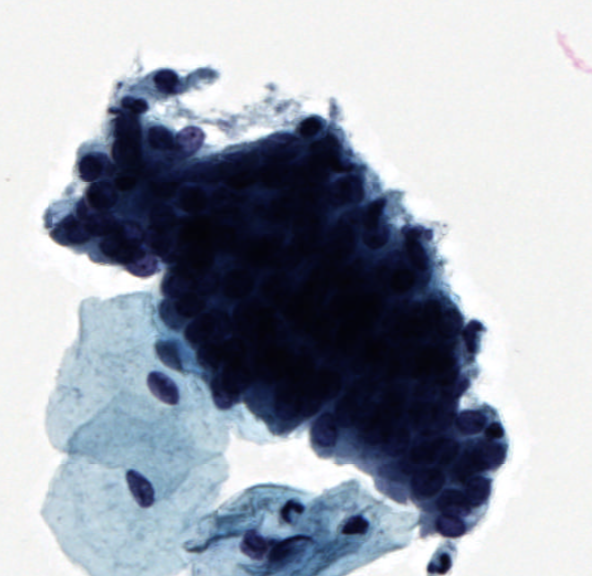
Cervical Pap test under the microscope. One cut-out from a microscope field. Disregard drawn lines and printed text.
Finding: endocervical glandular cell(s)
Category: normal cellular component